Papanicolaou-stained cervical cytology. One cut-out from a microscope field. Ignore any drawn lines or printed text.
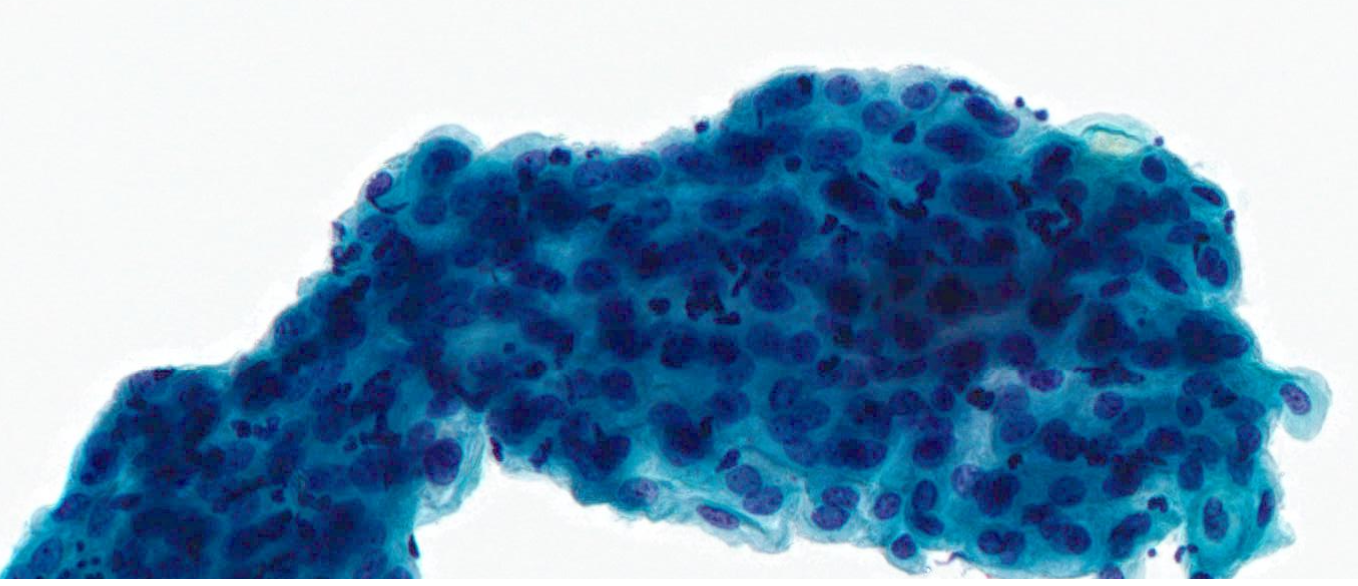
This shows squamous metaplasia.